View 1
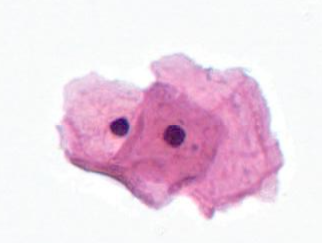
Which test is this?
Gynecologic cytology (Pap test).
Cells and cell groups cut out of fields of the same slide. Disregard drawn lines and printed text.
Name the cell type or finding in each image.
The finding here is superficial squamous cell(s).
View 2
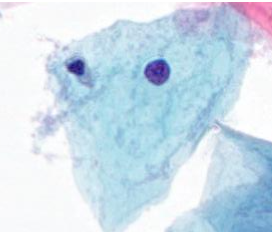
Seen here: superficial squamous cell(s) (category: normal cellular component).
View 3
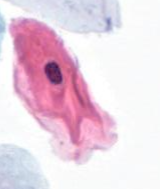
The finding here is superficial squamous cell(s).